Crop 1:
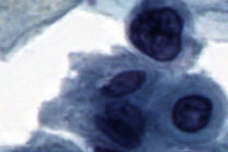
Gynecologic cytology (Pap test).
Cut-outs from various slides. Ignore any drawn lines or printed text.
Interpretation: high-grade squamous intraepithelial lesion (HSIL).
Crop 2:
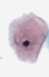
Seen here: superficial squamous cell(s) (category: normal cellular component).
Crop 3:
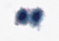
The finding here is basal cell(s).
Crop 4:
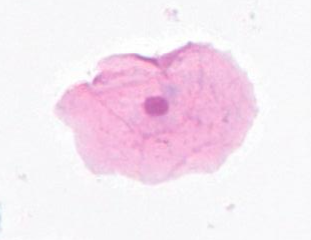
Read as superficial squamous cell(s).
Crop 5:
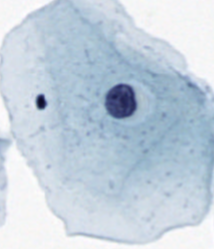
Read as intermediate squamous cell(s).
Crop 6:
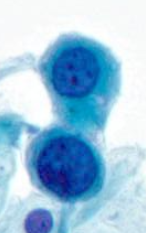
Seen here: high-grade squamous intraepithelial lesion (HSIL) (category: epithelial cell abnormality, squamous).